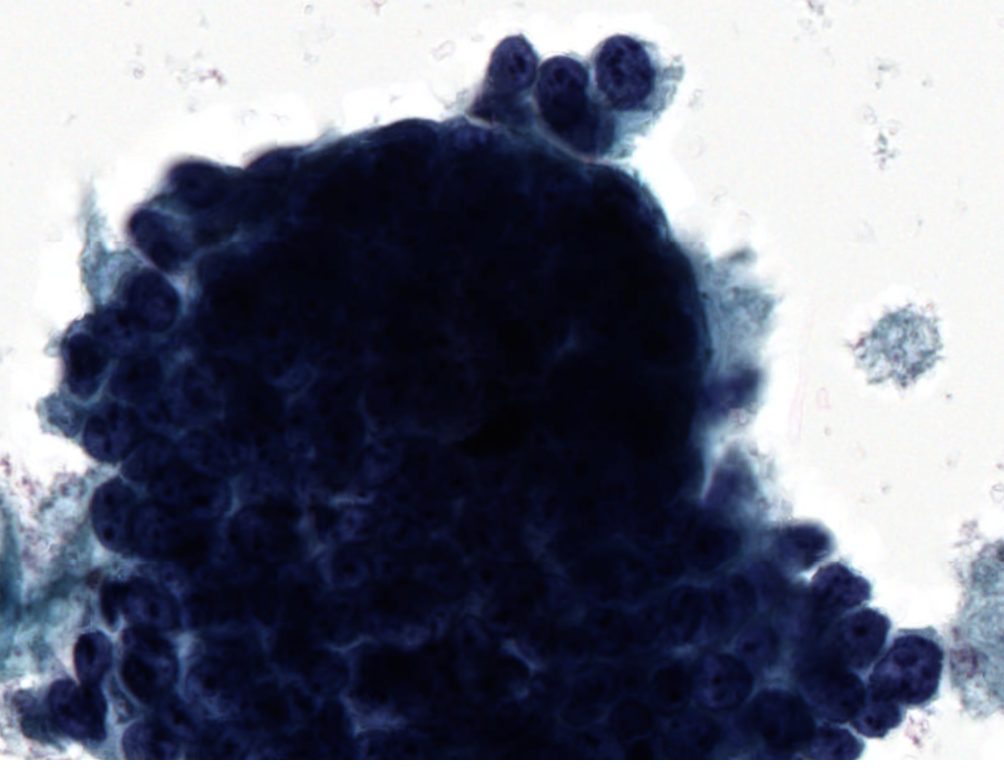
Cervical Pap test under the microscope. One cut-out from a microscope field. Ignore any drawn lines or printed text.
Finding: endometrial cells